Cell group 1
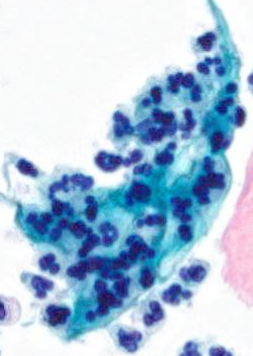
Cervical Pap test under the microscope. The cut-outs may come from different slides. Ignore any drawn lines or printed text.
Neutrophil(s).
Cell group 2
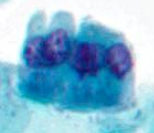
This shows endocervical glandular cell(s).
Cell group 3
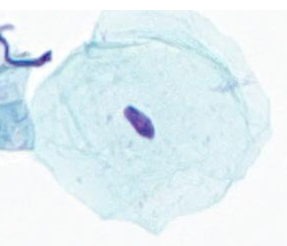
This shows atypical squamous cells of undetermined significance (ASC-US).
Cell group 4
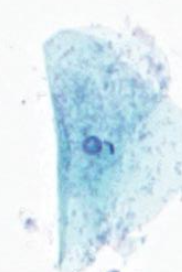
Interpretation: superficial squamous cell(s).
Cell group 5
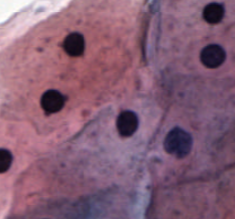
This shows superficial squamous cell(s).
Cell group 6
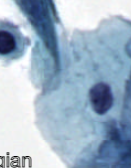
The finding here is intermediate squamous cell(s).